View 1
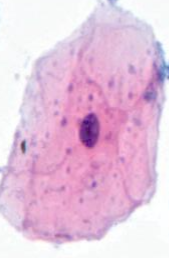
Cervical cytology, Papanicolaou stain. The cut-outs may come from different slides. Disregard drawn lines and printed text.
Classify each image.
Interpretation: superficial squamous cell(s).
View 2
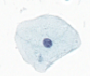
The finding here is intermediate squamous cell(s).
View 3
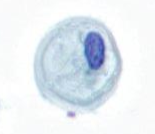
Read as squamous cell(s) with a perinuclear halo.
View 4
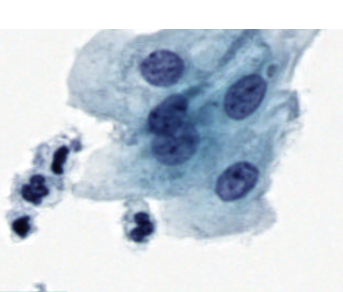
Squamous cell(s) with repair. Category: non-neoplastic finding.
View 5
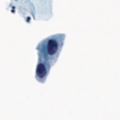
ASC-H. Category: epithelial cell abnormality, squamous.
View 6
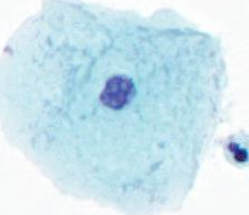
Gardnerella vaginalis. Category: organism.
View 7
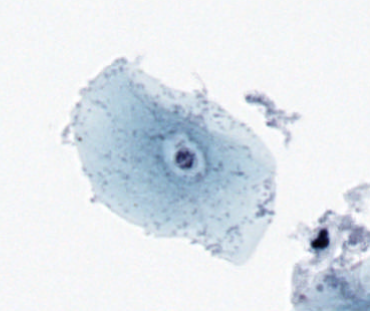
Interpretation: squamous cell(s) with a perinuclear halo.
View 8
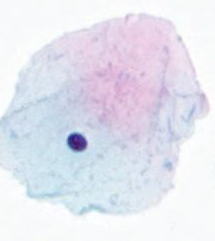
Seen here: superficial squamous cell(s) (category: normal cellular component).